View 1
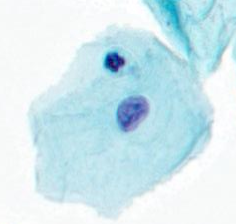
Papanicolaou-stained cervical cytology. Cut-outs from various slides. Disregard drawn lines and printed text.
The finding here is intermediate squamous cell(s).
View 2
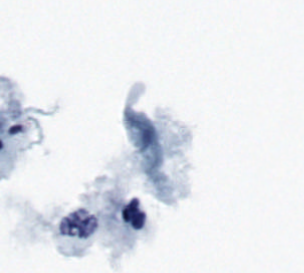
Read as Trichomonas vaginalis.